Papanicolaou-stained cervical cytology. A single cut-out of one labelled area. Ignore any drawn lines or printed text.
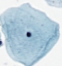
Finding: superficial squamous cell(s)
Category: normal cellular component